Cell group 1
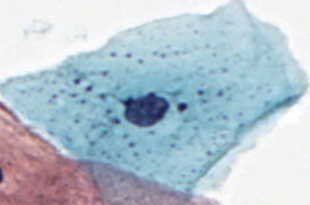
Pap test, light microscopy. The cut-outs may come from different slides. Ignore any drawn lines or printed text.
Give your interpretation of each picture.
This shows intermediate squamous cell(s).
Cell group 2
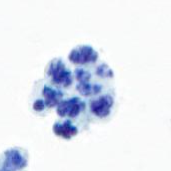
Neutrophil(s).
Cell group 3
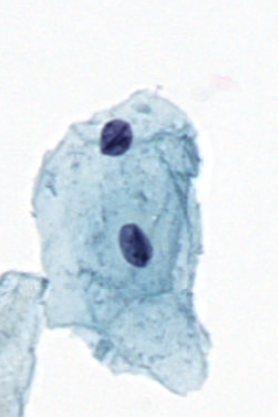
Intermediate squamous cell(s).
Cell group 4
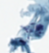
Interpretation: fungal organisms morphologically consistent with Candida spp.
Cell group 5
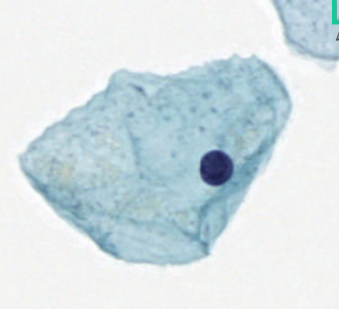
Read as intermediate squamous cell(s).
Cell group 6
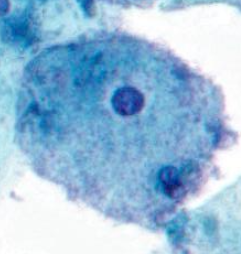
Seen here: Gardnerella vaginalis (category: organism).
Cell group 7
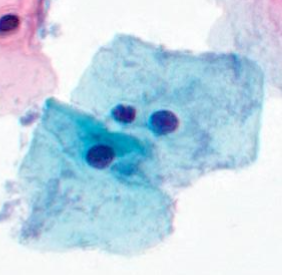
Seen here: intermediate squamous cell(s) (category: normal cellular component).
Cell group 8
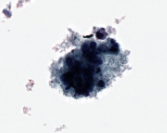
Seen here: HSIL (category: epithelial cell abnormality, squamous).